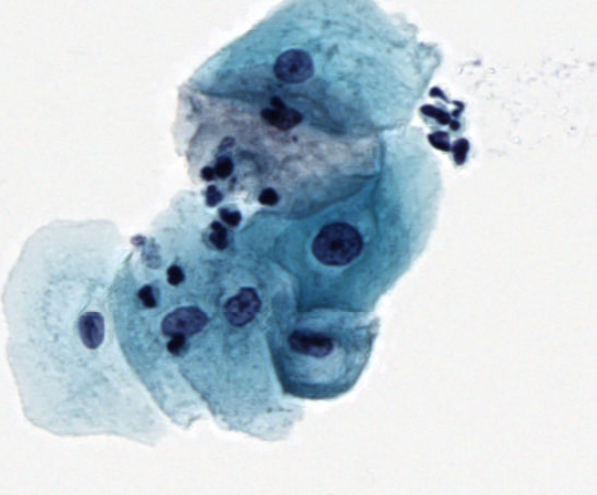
Cervical Pap test under the microscope.
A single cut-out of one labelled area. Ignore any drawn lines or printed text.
Seen here: intermediate squamous cell(s) (category: normal cellular component).